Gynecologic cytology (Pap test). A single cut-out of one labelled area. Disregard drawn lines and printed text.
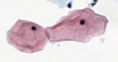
Superficial squamous cell(s). Category: normal cellular component.